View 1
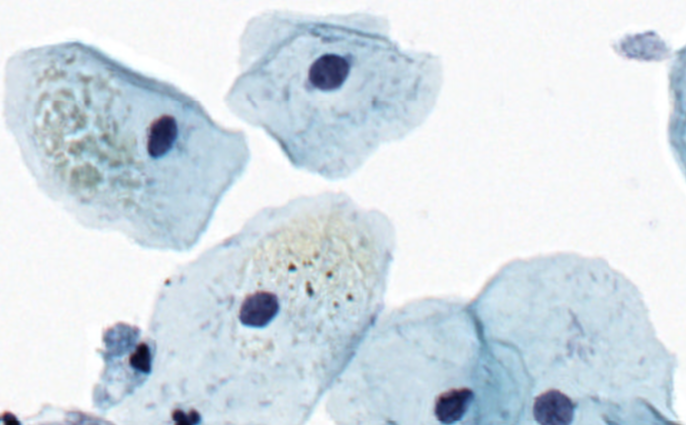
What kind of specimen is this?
Pap test, light microscopy.
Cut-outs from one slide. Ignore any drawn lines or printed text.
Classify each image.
Intermediate squamous cell(s). Category: normal cellular component.
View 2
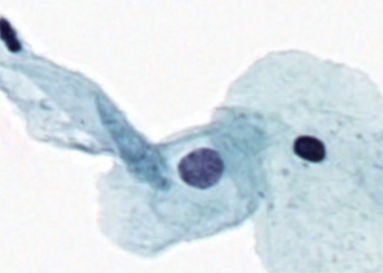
Read as intermediate squamous cell(s).
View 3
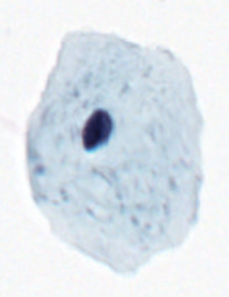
This shows superficial squamous cell(s).
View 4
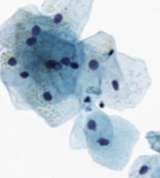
Interpretation: intermediate squamous cell(s).